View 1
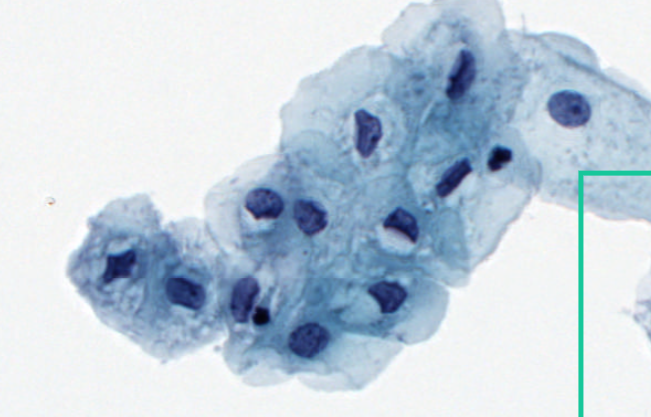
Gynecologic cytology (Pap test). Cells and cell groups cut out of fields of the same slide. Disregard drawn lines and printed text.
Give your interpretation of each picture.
Read as intermediate squamous cell(s).
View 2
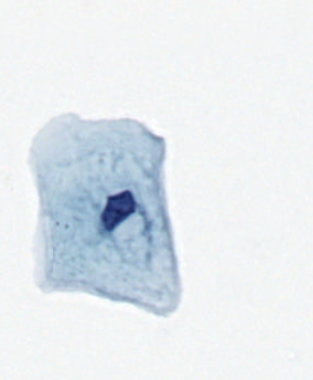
Seen here: intermediate squamous cell(s) (category: normal cellular component).
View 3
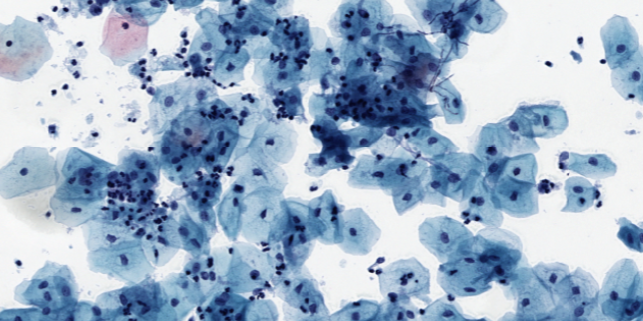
Read as intermediate squamous cell(s).
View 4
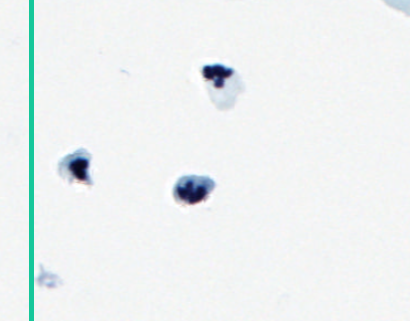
Interpretation: neutrophil(s).
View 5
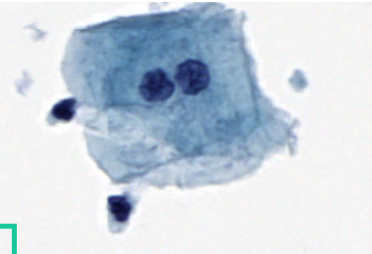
Interpretation: intermediate squamous cell(s).
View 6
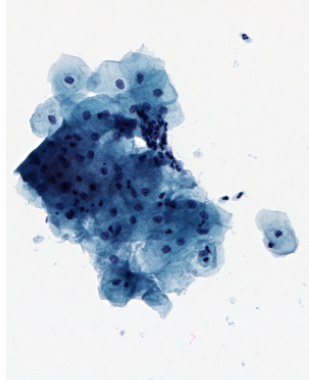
This shows intermediate squamous cell(s).